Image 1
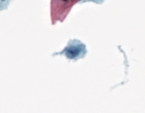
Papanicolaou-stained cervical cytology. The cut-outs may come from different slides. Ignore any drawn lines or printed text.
Read as Trichomonas vaginalis.
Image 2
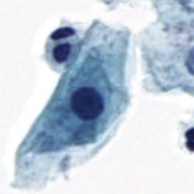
Intermediate squamous cell(s).
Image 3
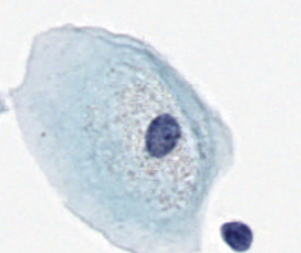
Intermediate squamous cell(s). Category: normal cellular component.